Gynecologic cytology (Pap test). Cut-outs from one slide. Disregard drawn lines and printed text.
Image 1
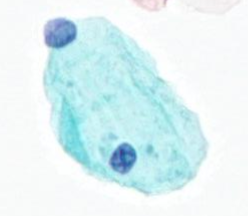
{"finding": "intermediate squamous cell(s)", "category": "normal cellular component"}
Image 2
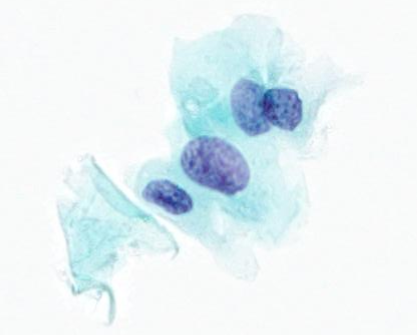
{"finding": "LSIL", "category": "epithelial cell abnormality, squamous"}
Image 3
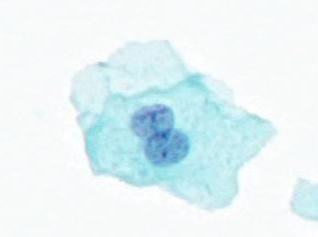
{"finding": "ASC-US", "category": "epithelial cell abnormality, squamous"}